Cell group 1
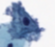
Cervical cytology, Papanicolaou stain.
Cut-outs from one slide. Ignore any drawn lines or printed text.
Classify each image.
Interpretation: shift in flora suggestive of bacterial vaginosis.
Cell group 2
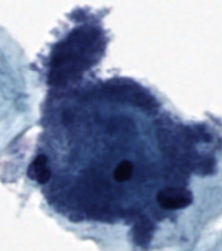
This shows shift in flora suggestive of bacterial vaginosis.
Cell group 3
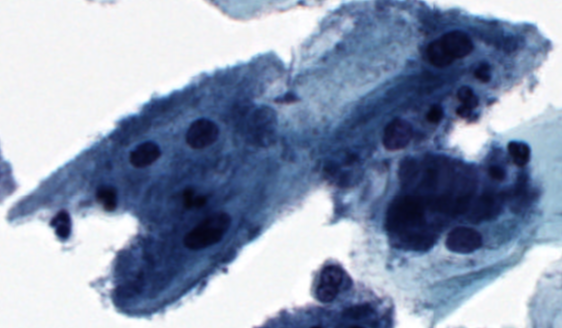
Read as shift in flora suggestive of bacterial vaginosis.
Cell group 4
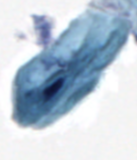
Seen here: superficial squamous cell(s) (category: normal cellular component).
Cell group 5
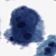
This shows shift in flora suggestive of bacterial vaginosis.
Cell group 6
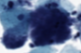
Interpretation: shift in flora suggestive of bacterial vaginosis.